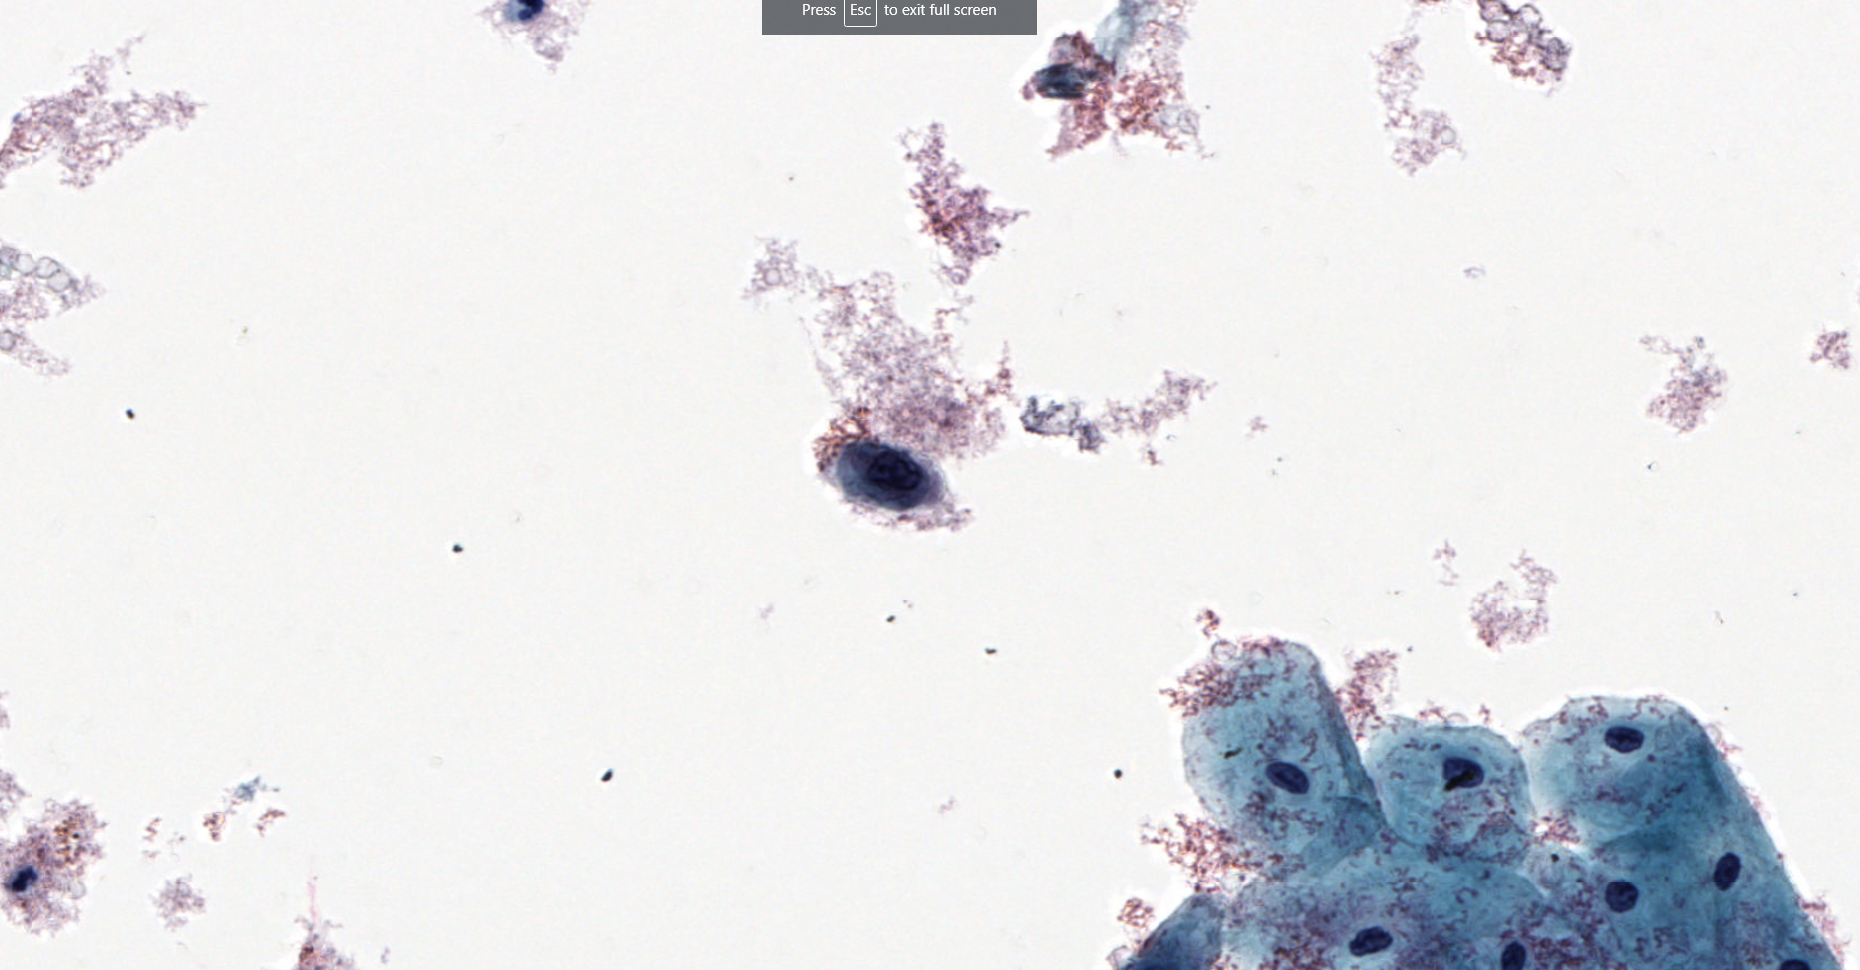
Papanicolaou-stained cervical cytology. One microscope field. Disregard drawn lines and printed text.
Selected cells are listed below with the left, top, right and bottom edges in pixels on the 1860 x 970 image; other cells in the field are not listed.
1. Intermediate squamous cell(s): left=1136, top=595, right=1552, bottom=930
2. Intermediate squamous cell(s): left=1359, top=707, right=1534, bottom=864
3. Intermediate squamous cell(s): left=1597, top=676, right=1808, bottom=955